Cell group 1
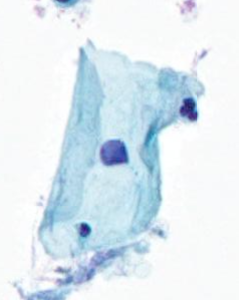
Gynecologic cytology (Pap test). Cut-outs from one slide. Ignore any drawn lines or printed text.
{"finding": "intermediate squamous cell(s)", "category": "normal cellular component"}
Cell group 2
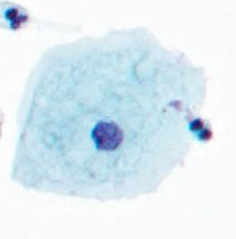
{"finding": "intermediate squamous cell(s)", "category": "normal cellular component"}